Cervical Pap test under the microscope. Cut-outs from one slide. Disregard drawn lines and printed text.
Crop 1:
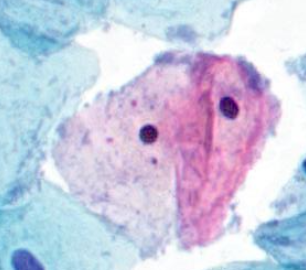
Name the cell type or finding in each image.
Superficial squamous cell(s).
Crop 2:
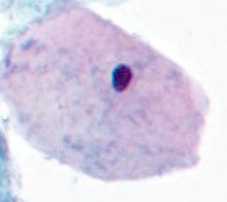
The finding here is superficial squamous cell(s).
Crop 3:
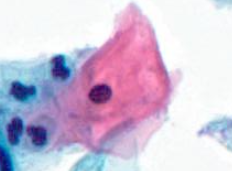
Read as superficial squamous cell(s).
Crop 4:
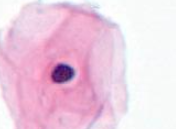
Seen here: superficial squamous cell(s) (category: normal cellular component).
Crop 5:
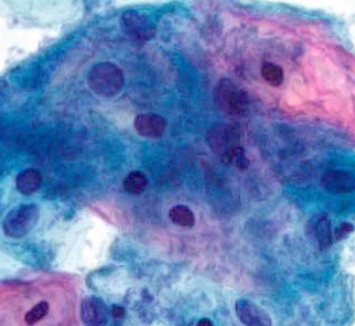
Gardnerella vaginalis.